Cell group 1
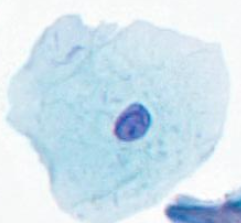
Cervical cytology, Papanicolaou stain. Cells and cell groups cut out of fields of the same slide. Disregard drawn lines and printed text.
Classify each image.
Seen here: intermediate squamous cell(s) (category: normal cellular component).
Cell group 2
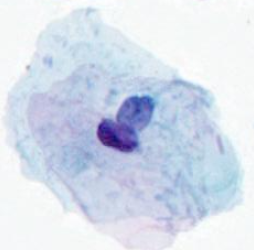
Intermediate squamous cell(s). Category: normal cellular component.
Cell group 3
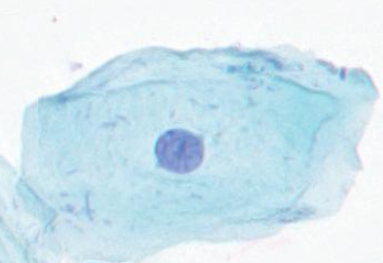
This shows intermediate squamous cell(s).
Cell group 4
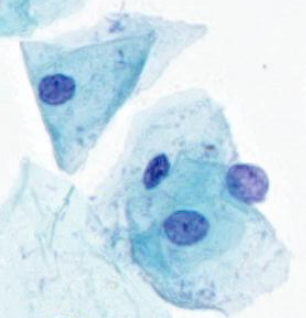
The finding here is intermediate squamous cell(s).
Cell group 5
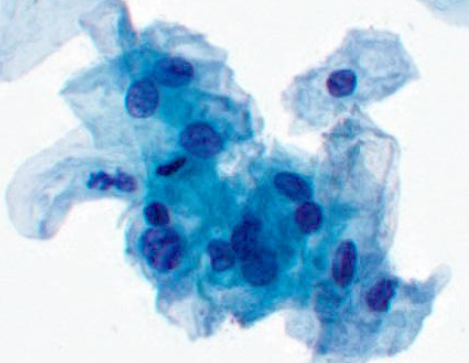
Seen here: shift in flora suggestive of bacterial vaginosis (category: organism).